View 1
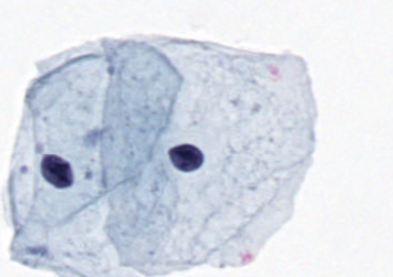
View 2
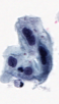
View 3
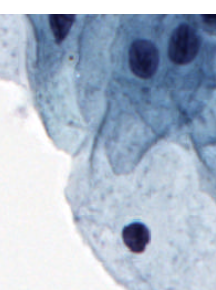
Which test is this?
Gynecologic cytology (Pap test).
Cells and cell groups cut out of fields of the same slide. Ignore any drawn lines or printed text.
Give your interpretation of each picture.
View 1: intermediate squamous cell(s)
View 2: low-grade squamous intraepithelial lesion (LSIL)
View 3: intermediate squamous cell(s)